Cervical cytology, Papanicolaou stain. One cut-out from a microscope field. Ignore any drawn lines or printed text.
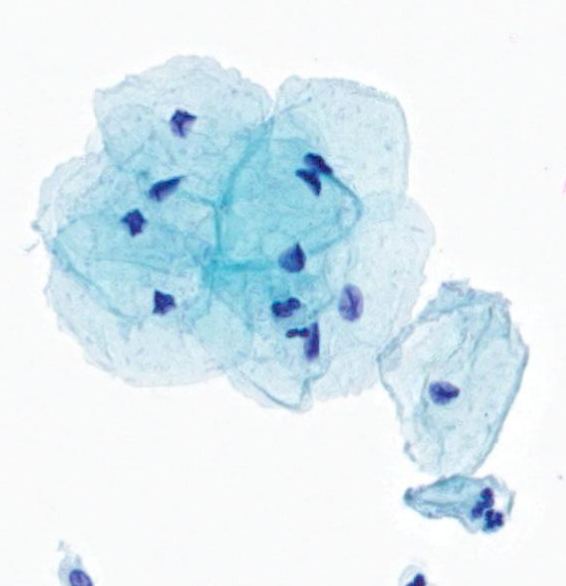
Interpretation: intermediate squamous cell(s).